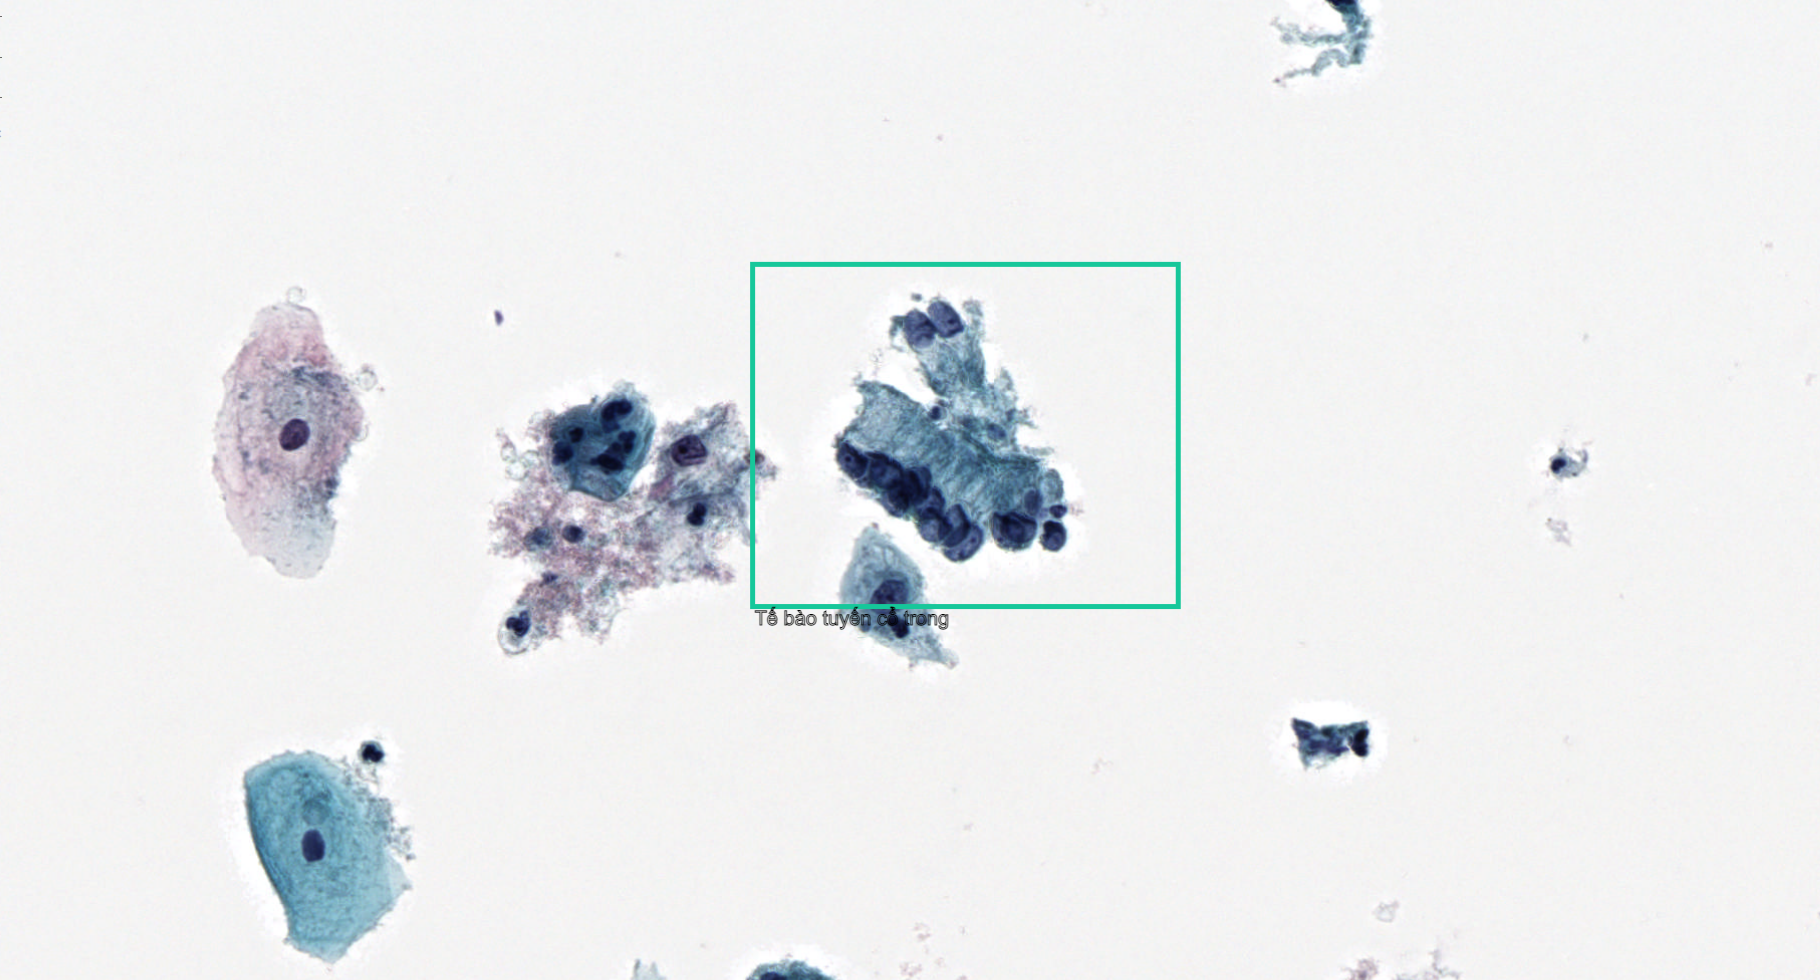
Cervical cytology, Papanicolaou stain.
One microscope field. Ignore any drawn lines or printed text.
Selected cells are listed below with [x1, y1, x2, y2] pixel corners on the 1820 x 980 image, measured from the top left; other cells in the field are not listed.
Superficial squamous cell(s) at [179, 273, 440, 622]
Superficial squamous cell(s) at [199, 735, 507, 970]
Endocervical glandular cell(s) at [753, 264, 1178, 607]